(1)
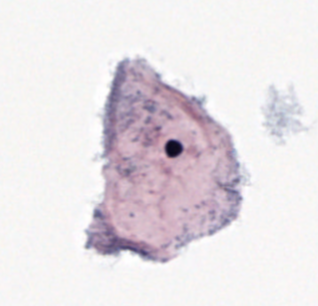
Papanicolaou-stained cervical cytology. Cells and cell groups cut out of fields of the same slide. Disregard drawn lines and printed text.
Finding: superficial squamous cell(s)
Category: normal cellular component
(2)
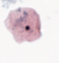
Finding: superficial squamous cell(s)
Category: normal cellular component
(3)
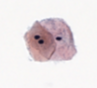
Finding: superficial squamous cell(s)
Category: normal cellular component
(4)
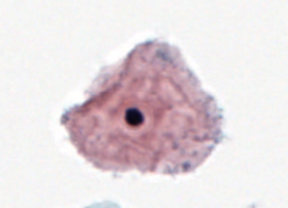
Finding: superficial squamous cell(s)
Category: normal cellular component
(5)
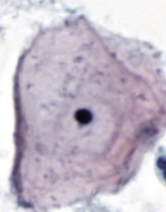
Finding: superficial squamous cell(s)
Category: normal cellular component
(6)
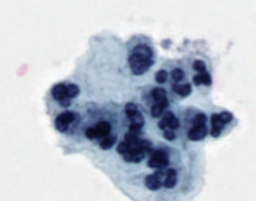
Finding: polymorphonuclear neutrophil(s)